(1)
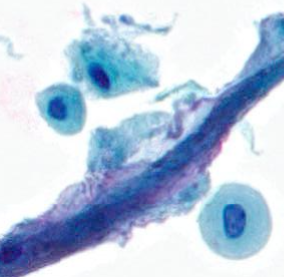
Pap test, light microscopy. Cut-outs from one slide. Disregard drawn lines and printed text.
Finding: parabasal cell(s)
Category: normal cellular component
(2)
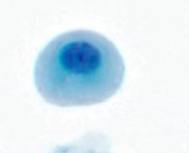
Finding: parabasal cell(s)
Category: normal cellular component
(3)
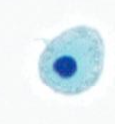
Finding: parabasal cell(s)
Category: normal cellular component
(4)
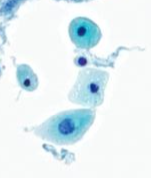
Finding: squamous metaplasia
Category: non-neoplastic finding
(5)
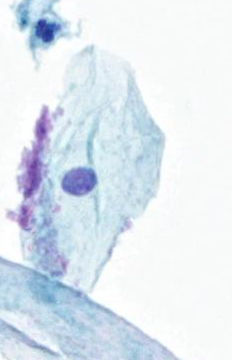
Finding: intermediate squamous cell(s)
Category: normal cellular component
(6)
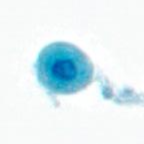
Finding: parabasal cell(s)
Category: normal cellular component